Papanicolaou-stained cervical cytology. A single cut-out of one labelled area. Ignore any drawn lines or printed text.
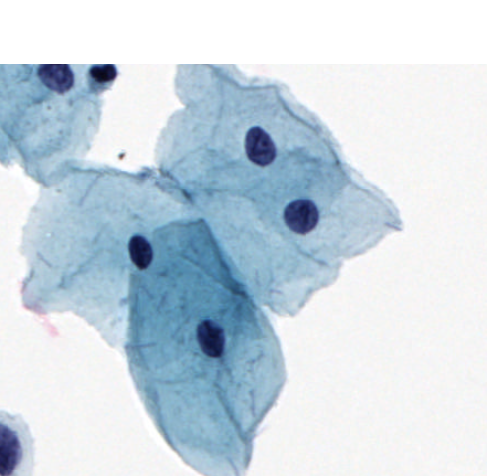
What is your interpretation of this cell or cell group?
This shows intermediate squamous cell(s).